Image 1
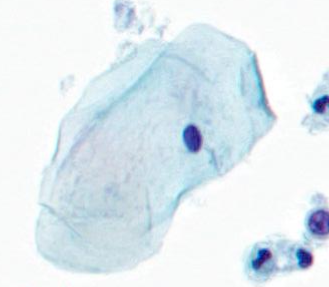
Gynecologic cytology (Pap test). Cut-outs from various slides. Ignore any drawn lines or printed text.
{"finding": "superficial squamous cell(s)", "category": "normal cellular component"}
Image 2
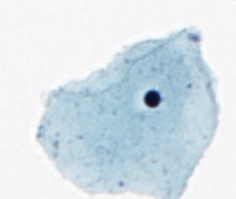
{"finding": "superficial squamous cell(s)", "category": "normal cellular component"}
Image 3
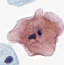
{"finding": "superficial squamous cell(s)", "category": "normal cellular component"}
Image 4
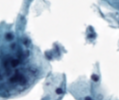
{"finding": "Trichomonas vaginalis", "category": "organism"}
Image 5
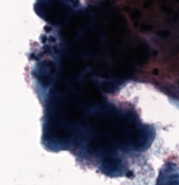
{"finding": "HSV-infected cell(s)", "category": "organism"}